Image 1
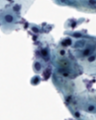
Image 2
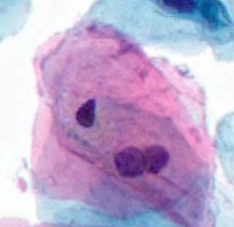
Gynecologic cytology (Pap test).
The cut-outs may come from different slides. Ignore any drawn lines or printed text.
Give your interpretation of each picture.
Image 1: atypical squamous cells, cannot exclude HSIL (ASC-H)
Image 2: ASC-US